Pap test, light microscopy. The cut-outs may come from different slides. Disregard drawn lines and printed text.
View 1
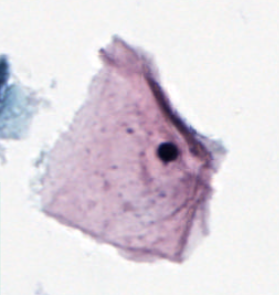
Interpretation: superficial squamous cell(s).
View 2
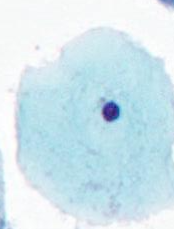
Read as superficial squamous cell(s).